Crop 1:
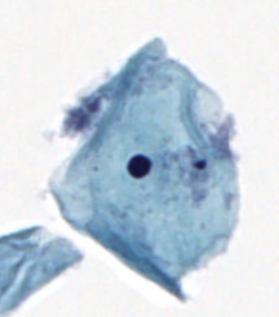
Gynecologic cytology (Pap test).
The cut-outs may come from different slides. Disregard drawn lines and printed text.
Seen here: superficial squamous cell(s) (category: normal cellular component).
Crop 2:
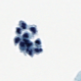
Neutrophil(s).
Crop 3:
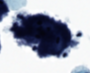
Seen here: shift in flora suggestive of bacterial vaginosis (category: organism).
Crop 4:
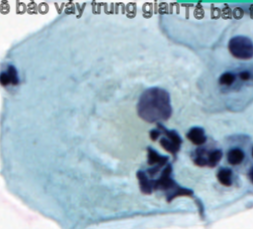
Intermediate squamous cell(s). Category: normal cellular component.
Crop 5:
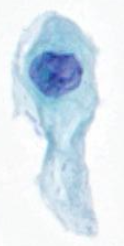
The finding here is atypical squamous cells of undetermined significance (ASC-US).
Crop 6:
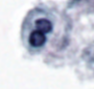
Interpretation: neutrophil(s).
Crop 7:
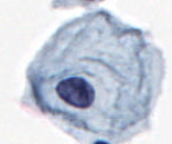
Intermediate squamous cell(s).
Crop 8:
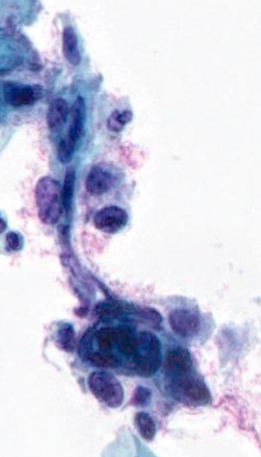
Read as high-grade squamous intraepithelial lesion (HSIL).